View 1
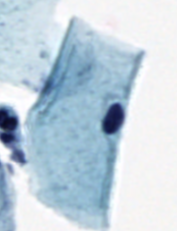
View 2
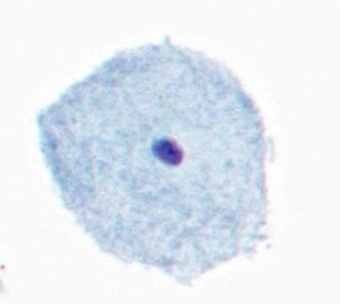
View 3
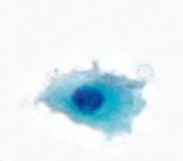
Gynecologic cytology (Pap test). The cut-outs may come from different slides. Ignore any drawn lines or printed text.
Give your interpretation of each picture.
View 1: superficial squamous cell(s)
View 2: Gardnerella vaginalis (shift in flora suggestive of bacterial vaginosis)
View 3: squamous metaplasia